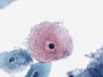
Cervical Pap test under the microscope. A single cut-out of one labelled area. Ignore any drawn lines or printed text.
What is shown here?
The finding here is squamous cell(s) with a perinuclear halo.